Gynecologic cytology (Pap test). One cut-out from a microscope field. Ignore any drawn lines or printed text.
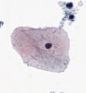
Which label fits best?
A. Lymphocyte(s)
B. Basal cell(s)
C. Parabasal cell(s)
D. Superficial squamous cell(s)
D. Superficial squamous cell(s)